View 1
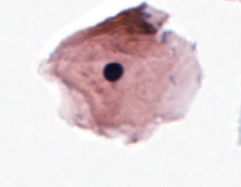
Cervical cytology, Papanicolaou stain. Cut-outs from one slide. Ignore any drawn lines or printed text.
Finding: superficial squamous cell(s)
Category: normal cellular component
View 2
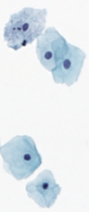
Finding: intermediate squamous cell(s)
Category: normal cellular component
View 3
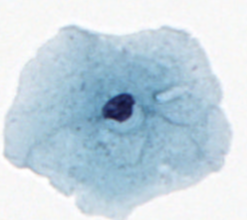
Finding: intermediate squamous cell(s)
Category: normal cellular component
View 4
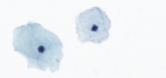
Finding: intermediate squamous cell(s)
Category: normal cellular component
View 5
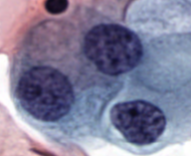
Finding: low-grade squamous intraepithelial lesion (LSIL)
Category: epithelial cell abnormality, squamous